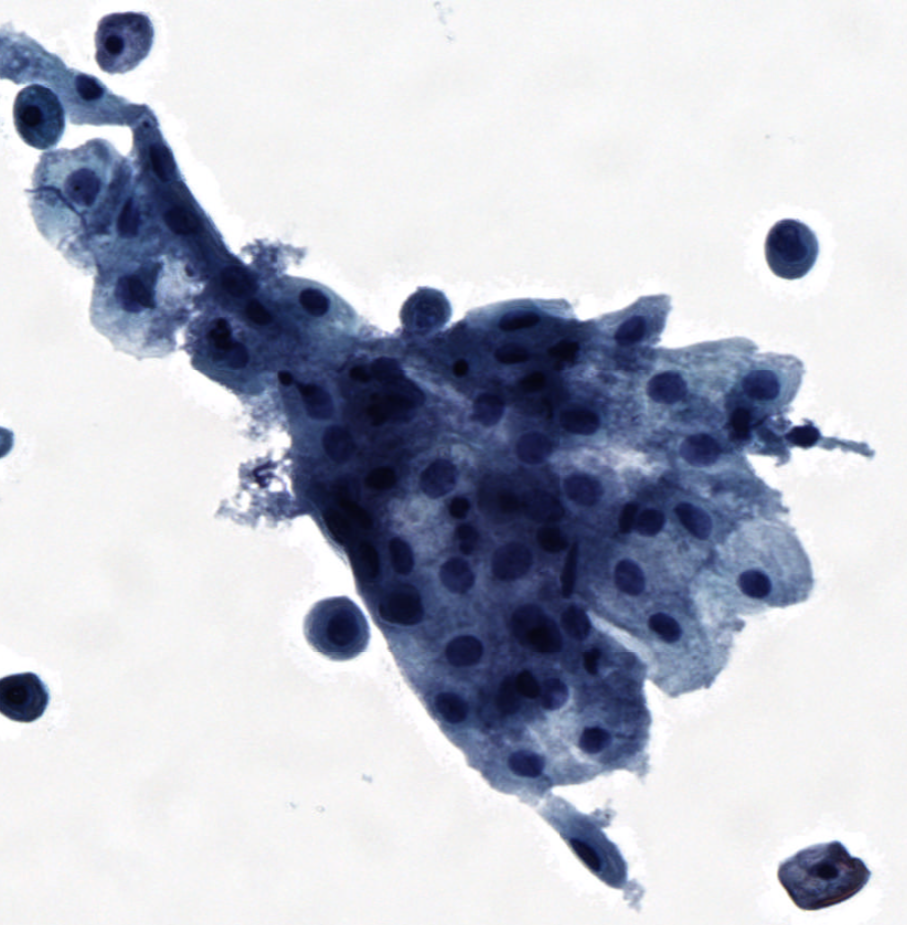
Cervical Pap test under the microscope.
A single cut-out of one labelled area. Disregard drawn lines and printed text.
Read as parabasal cell(s).